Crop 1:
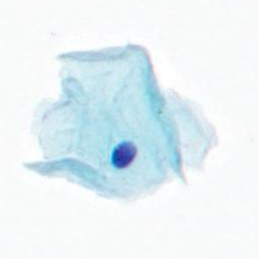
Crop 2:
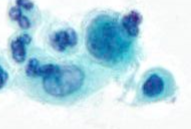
Cervical Pap test under the microscope.
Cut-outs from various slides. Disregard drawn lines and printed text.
Crop 1: intermediate squamous cell(s)
Crop 2: squamous metaplasia